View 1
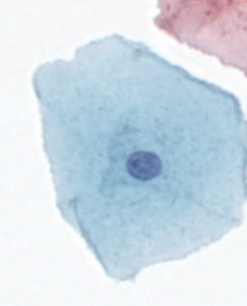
Gynecologic cytology (Pap test).
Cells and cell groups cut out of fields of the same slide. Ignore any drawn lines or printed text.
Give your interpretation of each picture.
Intermediate squamous cell(s).
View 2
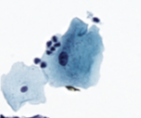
Read as atypical squamous cells of undetermined significance (ASC-US).